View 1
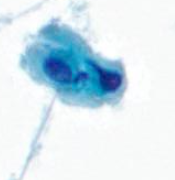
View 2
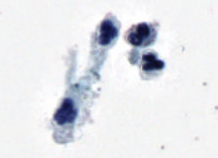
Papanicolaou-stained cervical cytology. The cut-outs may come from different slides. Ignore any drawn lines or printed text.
View 1: parabasal cell(s)
View 2: neutrophil(s)